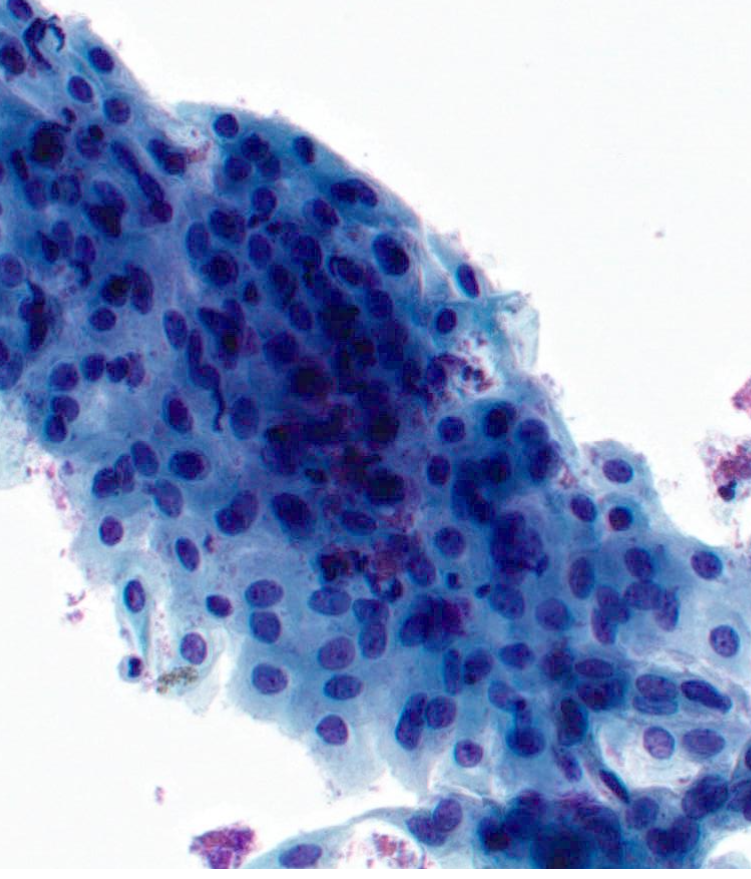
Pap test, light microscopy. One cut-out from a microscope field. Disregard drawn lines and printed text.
Read as squamous metaplasia.